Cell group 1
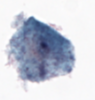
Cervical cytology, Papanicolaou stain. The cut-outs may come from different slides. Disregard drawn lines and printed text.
Read as Gardnerella vaginalis (shift in flora suggestive of bacterial vaginosis).
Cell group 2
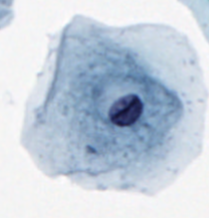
This shows intermediate squamous cell(s).
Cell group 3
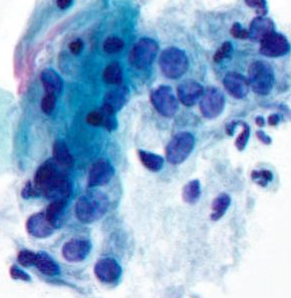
The finding here is atypical endocervical cells, favor neoplastic.
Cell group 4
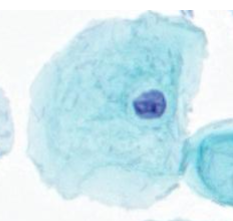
This shows intermediate squamous cell(s).
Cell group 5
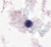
The finding here is polymorphonuclear neutrophil(s).
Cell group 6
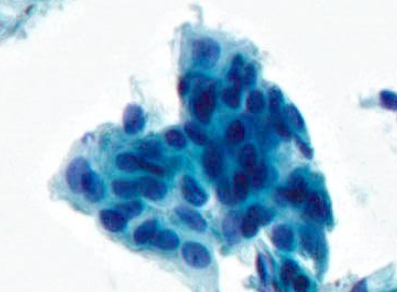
Squamous metaplasia. Category: non-neoplastic finding.